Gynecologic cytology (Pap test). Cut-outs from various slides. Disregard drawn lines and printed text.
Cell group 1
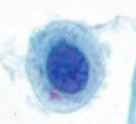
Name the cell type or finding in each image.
The finding here is atypical squamous cells, cannot exclude HSIL (ASC-H).
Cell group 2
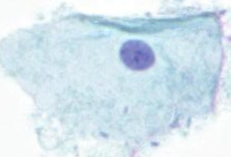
Intermediate squamous cell(s).
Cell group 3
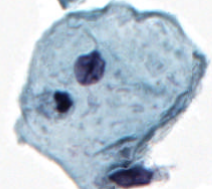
Read as intermediate squamous cell(s).
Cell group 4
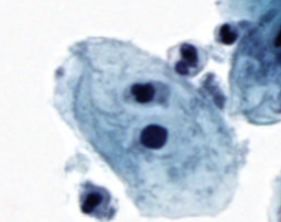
Seen here: superficial squamous cell(s) (category: normal cellular component).
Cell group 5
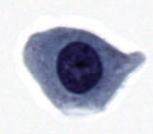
Atypical squamous cells, cannot exclude HSIL (ASC-H).